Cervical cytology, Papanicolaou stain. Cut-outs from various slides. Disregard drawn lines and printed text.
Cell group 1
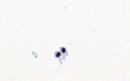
Read as polymorphonuclear neutrophil(s).
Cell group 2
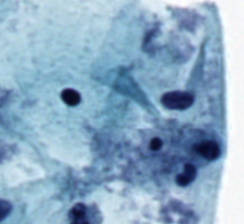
Interpretation: Gardnerella vaginalis (shift in flora suggestive of bacterial vaginosis).
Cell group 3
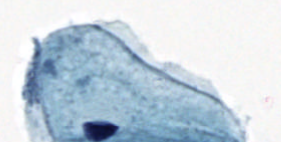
Read as superficial squamous cell(s).
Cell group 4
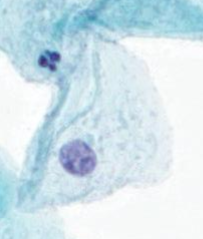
Intermediate squamous cell(s). Category: normal cellular component.
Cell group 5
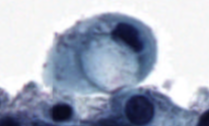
Squamous metaplasia. Category: non-neoplastic finding.
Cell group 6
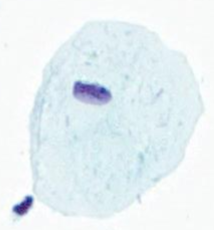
Intermediate squamous cell(s).
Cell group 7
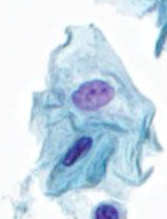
Intermediate squamous cell(s).
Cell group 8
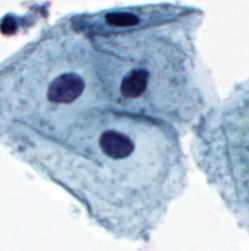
The finding here is intermediate squamous cell(s).